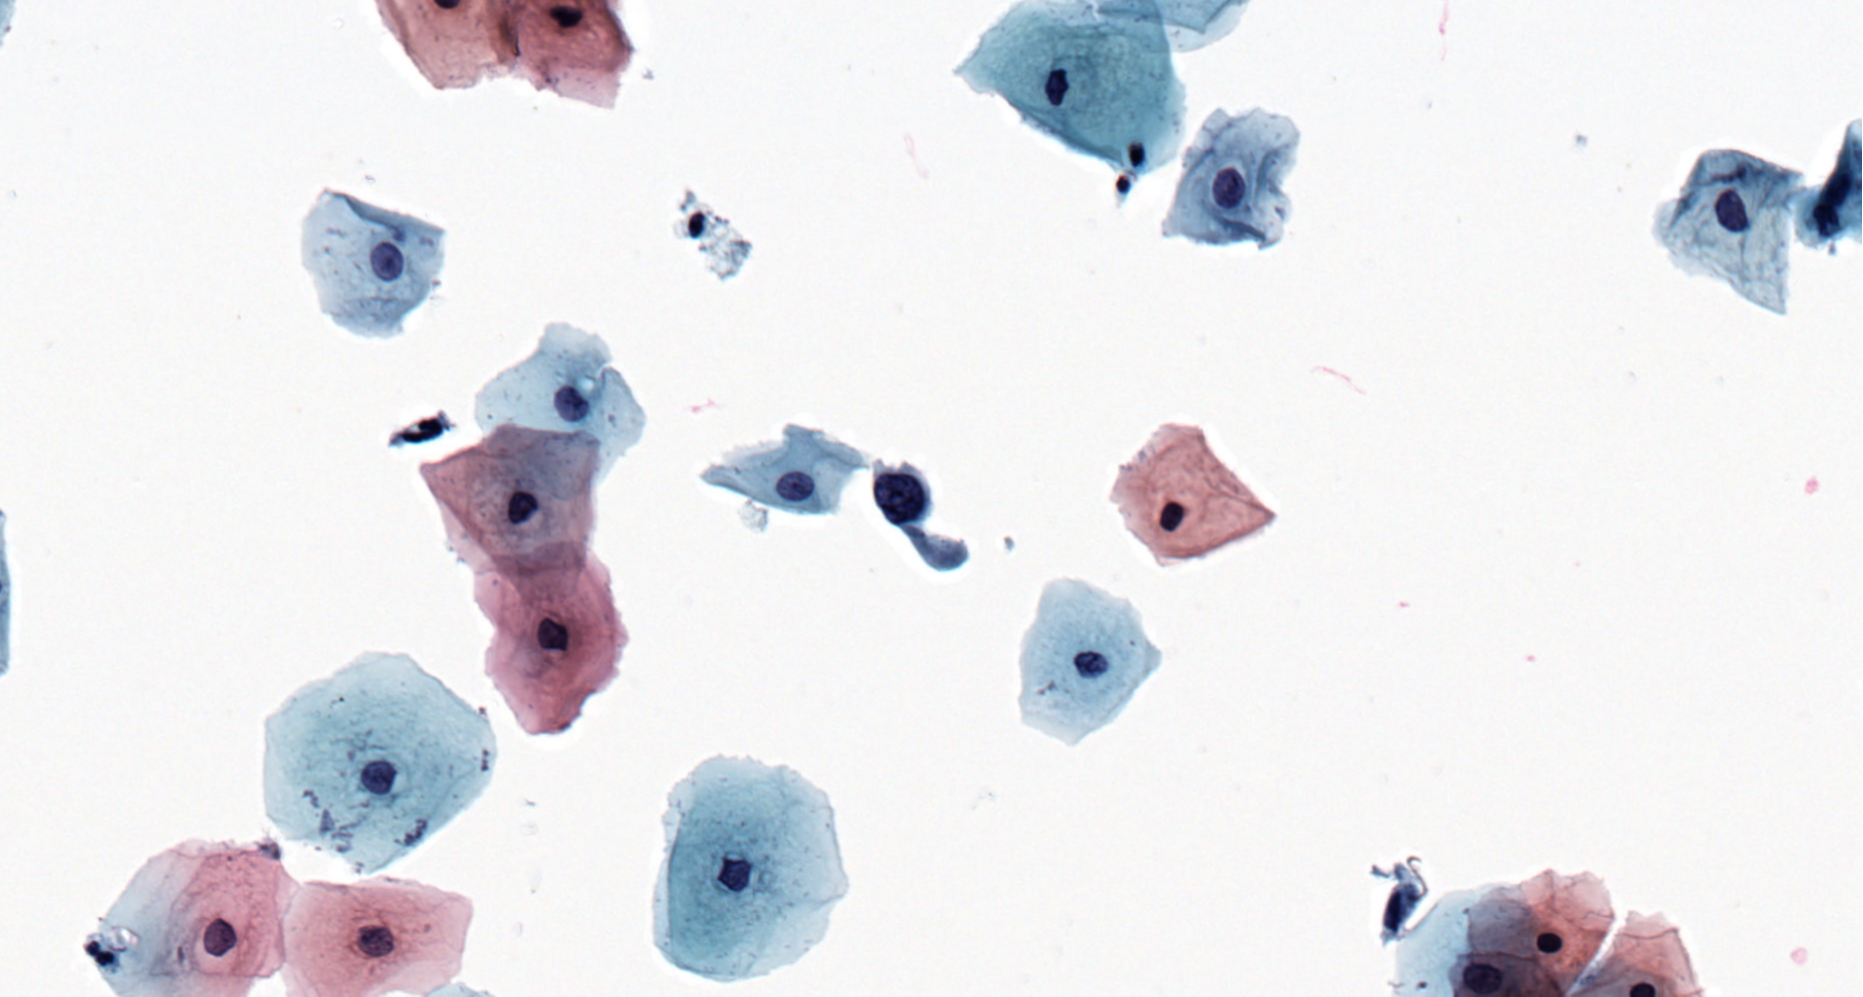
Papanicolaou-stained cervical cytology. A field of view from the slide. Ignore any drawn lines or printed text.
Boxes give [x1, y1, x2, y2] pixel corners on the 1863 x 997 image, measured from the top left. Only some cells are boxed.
- [416, 406, 674, 743]: superficial squamous cell(s)
- [851, 432, 996, 604]: HSIL
- [1083, 409, 1313, 585]: superficial squamous cell(s)